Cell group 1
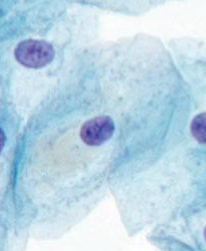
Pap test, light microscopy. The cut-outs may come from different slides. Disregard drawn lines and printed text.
Read as intermediate squamous cell(s).
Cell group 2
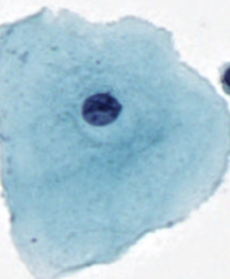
Intermediate squamous cell(s).
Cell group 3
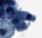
Endocervical cell(s). Category: normal cellular component.
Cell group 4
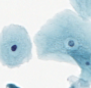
Superficial squamous cell(s).
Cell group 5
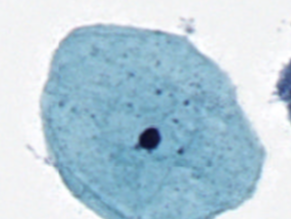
Interpretation: superficial squamous cell(s).